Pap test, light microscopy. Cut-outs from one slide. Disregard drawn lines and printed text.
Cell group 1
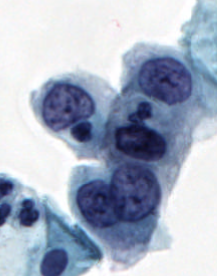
High-grade squamous intraepithelial lesion (HSIL). Category: epithelial cell abnormality, squamous.
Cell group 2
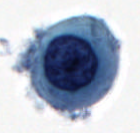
The finding here is high-grade squamous intraepithelial lesion (HSIL).
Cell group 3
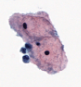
Read as superficial squamous cell(s).
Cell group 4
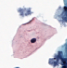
The finding here is superficial squamous cell(s).
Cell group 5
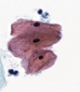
Interpretation: superficial squamous cell(s).